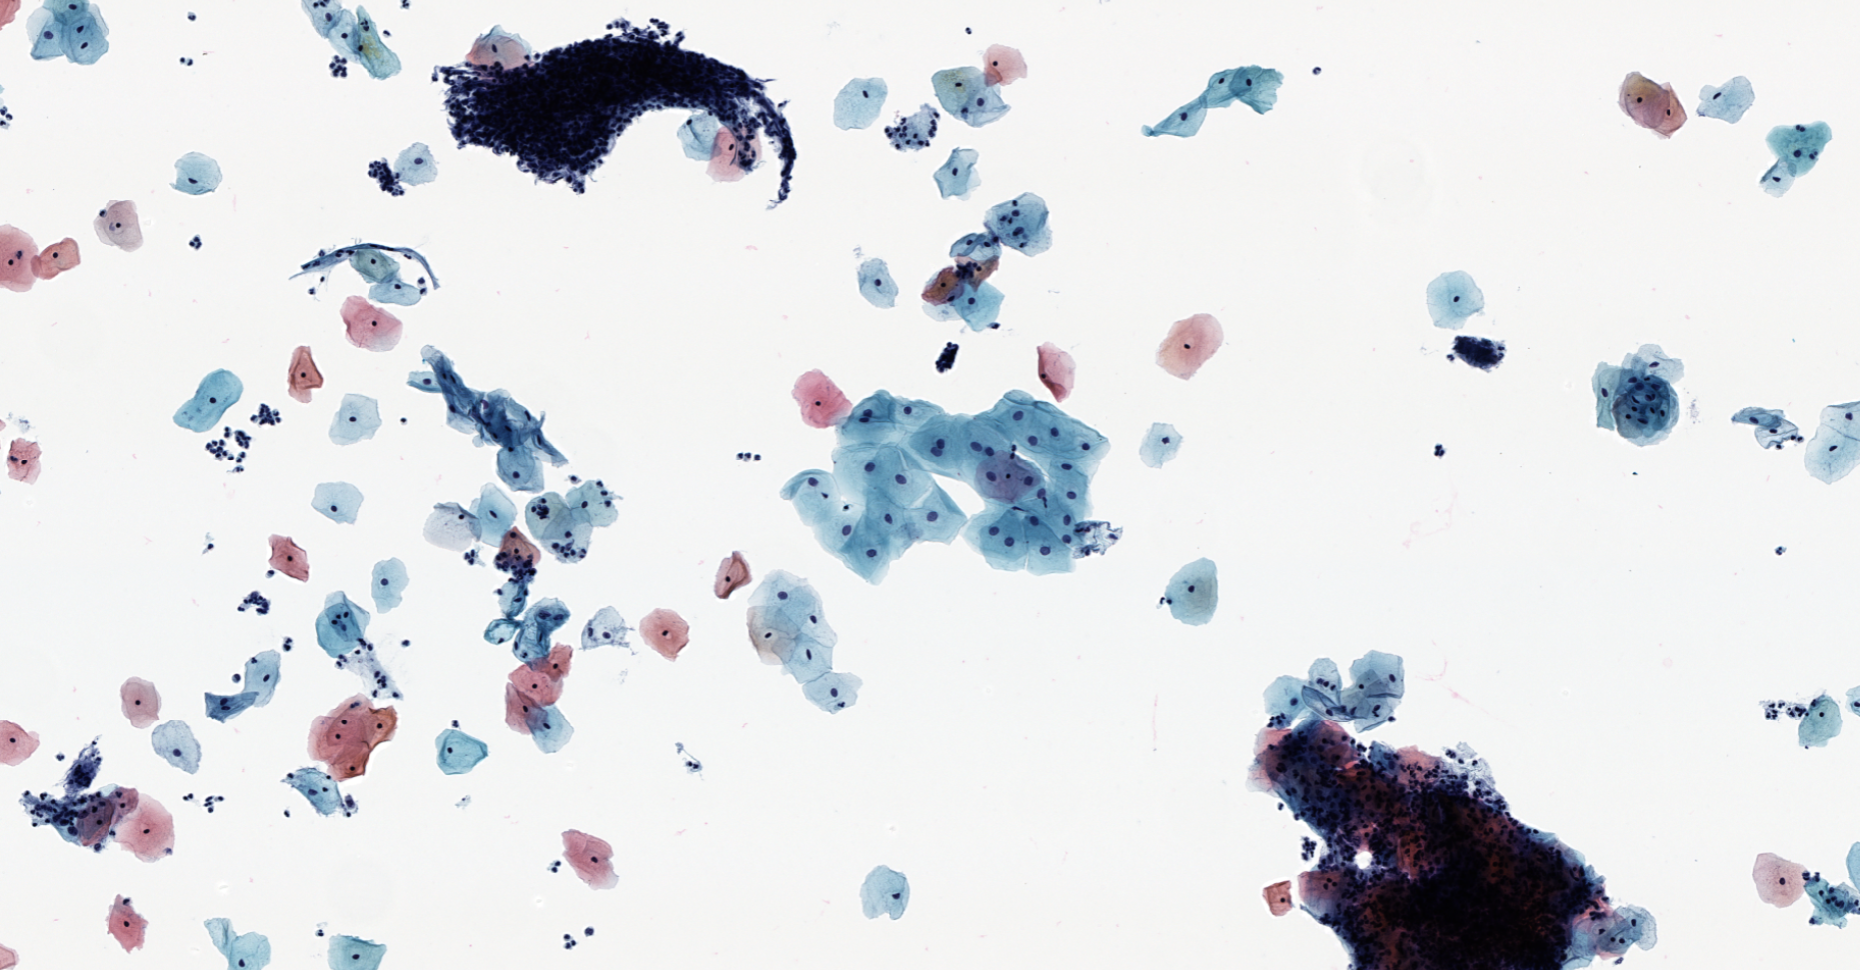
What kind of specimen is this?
Cervical cytology, Papanicolaou stain.
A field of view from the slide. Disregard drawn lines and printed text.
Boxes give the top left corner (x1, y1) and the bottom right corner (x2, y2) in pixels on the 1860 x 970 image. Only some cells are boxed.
1. Intermediate squamous cell(s): x1=885, y1=482, x2=984, y2=559